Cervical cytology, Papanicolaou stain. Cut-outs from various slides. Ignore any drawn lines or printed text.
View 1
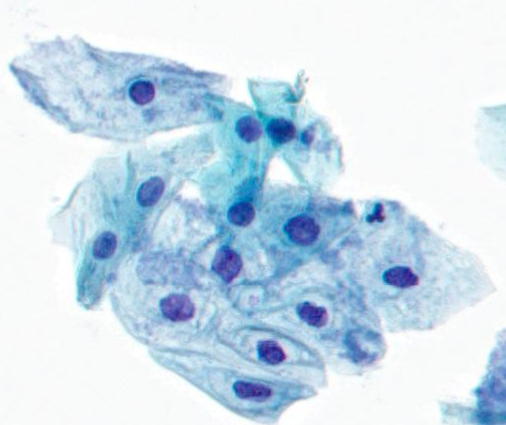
Finding: Gardnerella vaginalis
Category: organism
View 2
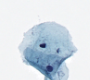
Finding: intermediate squamous cell(s)
Category: normal cellular component
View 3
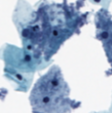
Finding: Gardnerella vaginalis
Category: organism